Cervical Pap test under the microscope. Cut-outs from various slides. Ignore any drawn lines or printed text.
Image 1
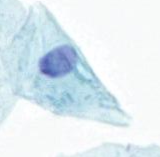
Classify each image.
Intermediate squamous cell(s).
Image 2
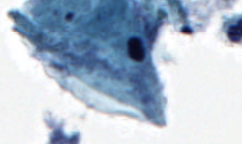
Superficial squamous cell(s). Category: normal cellular component.
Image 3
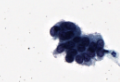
The finding here is endocervical cell(s).
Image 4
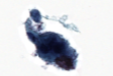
The finding here is atypical glandular cells, favor neoplastic (AGC-FN).
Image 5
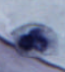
Polymorphonuclear neutrophil(s).